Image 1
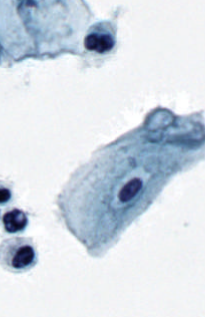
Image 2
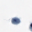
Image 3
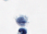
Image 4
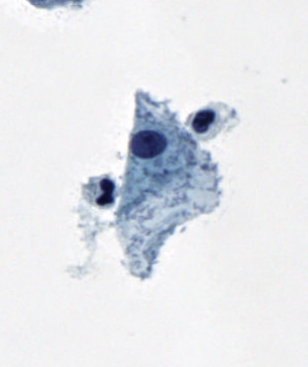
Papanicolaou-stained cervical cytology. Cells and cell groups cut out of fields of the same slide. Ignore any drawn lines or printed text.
Image 1: squamous cell(s) with a perinuclear halo
Image 2: Trichomonas vaginalis
Image 3: Trichomonas vaginalis
Image 4: intermediate squamous cell(s)